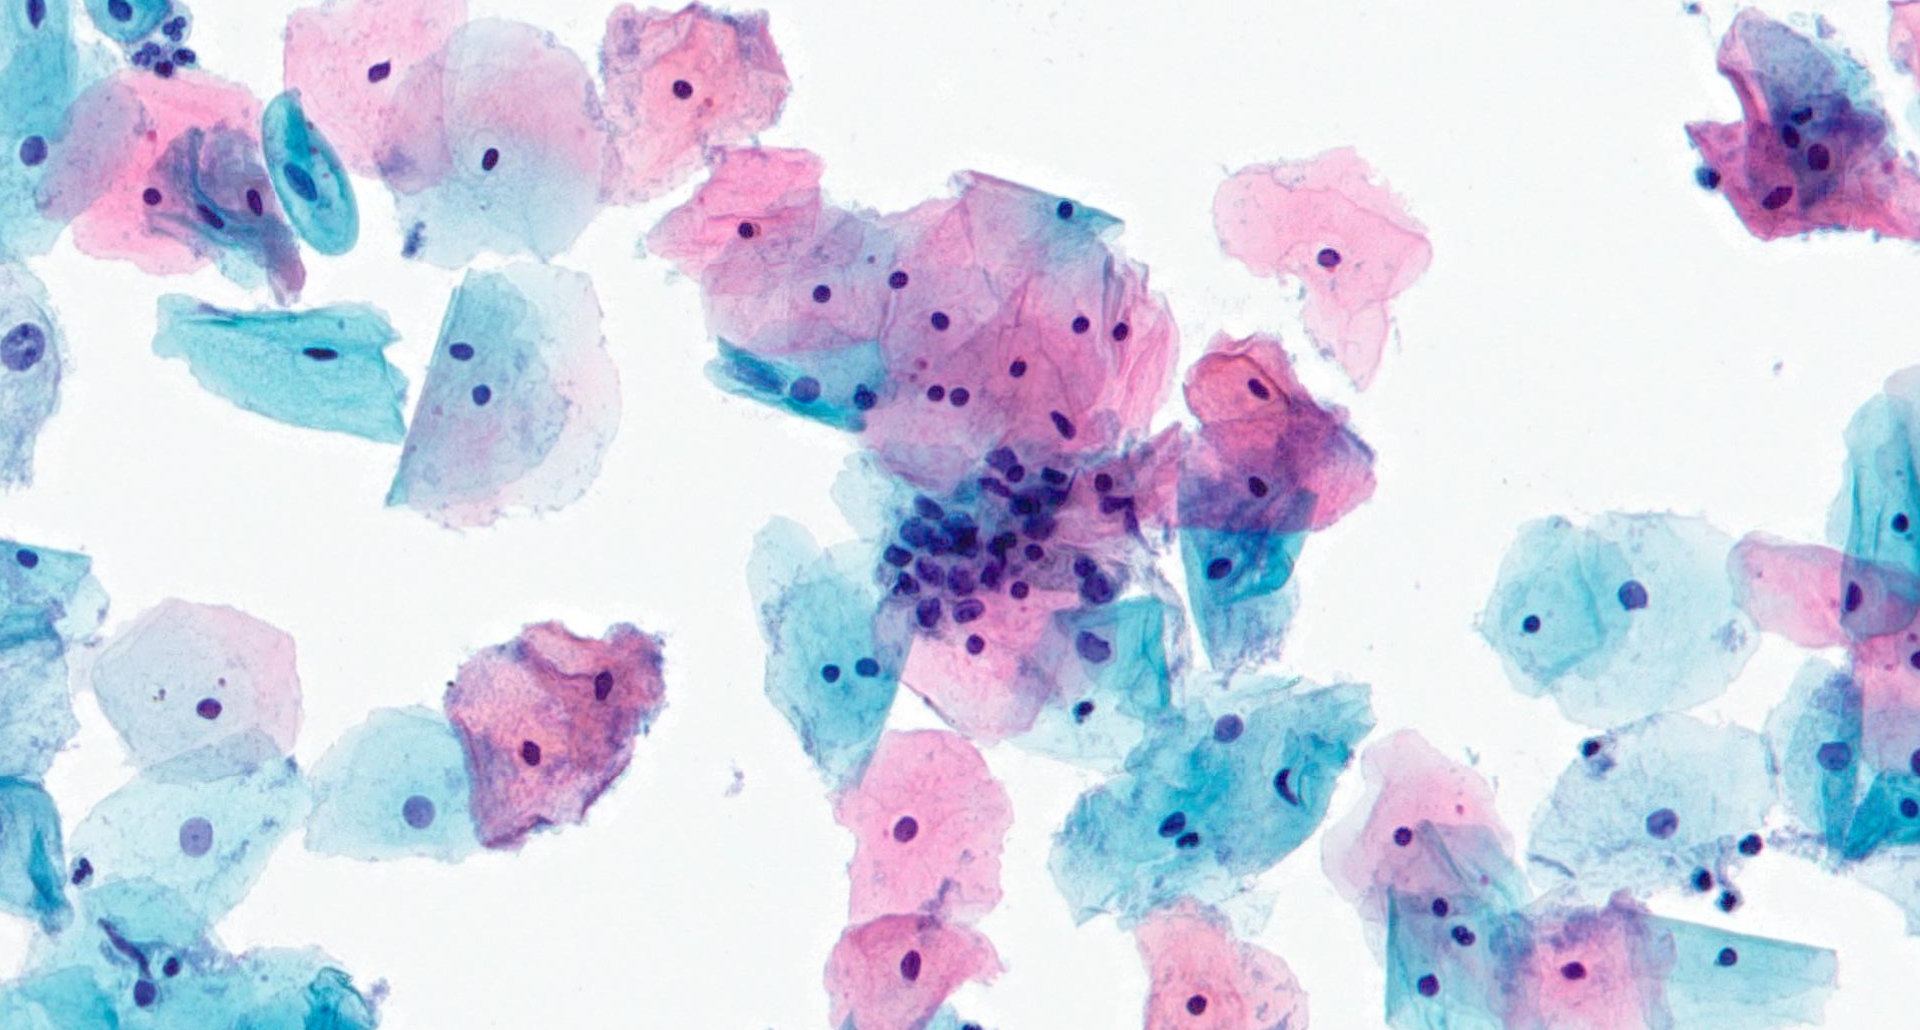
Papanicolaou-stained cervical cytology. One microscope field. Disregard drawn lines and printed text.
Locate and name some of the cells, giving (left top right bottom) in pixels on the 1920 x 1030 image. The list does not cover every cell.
Intermediate squamous cell(s) at (38 672 503 943)
Superficial squamous cell(s) at (137 261 629 543)
Superficial squamous cell(s) at (262 0 789 261)
Intermediate squamous cell(s) at (1462 469 1805 906)